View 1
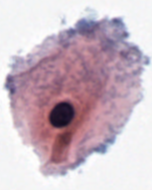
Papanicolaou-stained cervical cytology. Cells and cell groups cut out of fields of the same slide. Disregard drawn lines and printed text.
Superficial squamous cell(s). Category: normal cellular component.
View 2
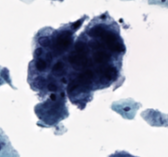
High-grade squamous intraepithelial lesion (HSIL). Category: epithelial cell abnormality, squamous.
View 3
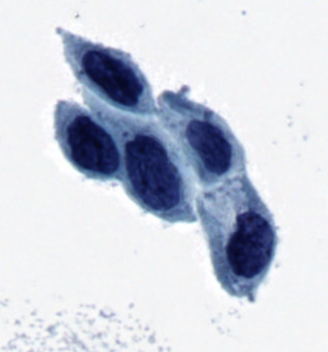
Interpretation: high-grade squamous intraepithelial lesion (HSIL).
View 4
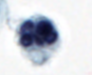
Read as polymorphonuclear neutrophil(s).
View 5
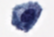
This shows low-grade squamous intraepithelial lesion (LSIL).